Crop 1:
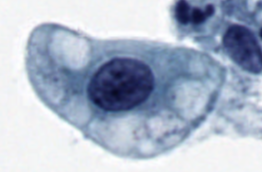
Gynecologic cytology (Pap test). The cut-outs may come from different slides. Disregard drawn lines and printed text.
Interpretation: histiocyte(s).
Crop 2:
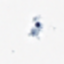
Interpretation: Trichomonas vaginalis.
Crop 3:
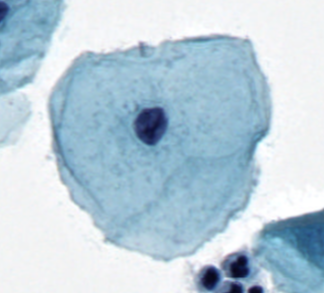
This shows intermediate squamous cell(s).
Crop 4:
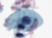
Parabasal cell(s). Category: normal cellular component.
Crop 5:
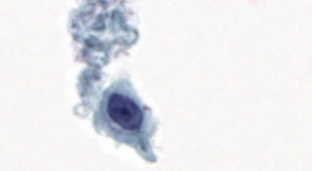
High-grade squamous intraepithelial lesion (HSIL). Category: epithelial cell abnormality, squamous.